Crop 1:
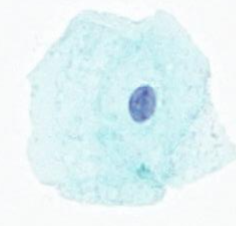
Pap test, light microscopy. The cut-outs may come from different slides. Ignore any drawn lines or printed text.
This shows intermediate squamous cell(s).
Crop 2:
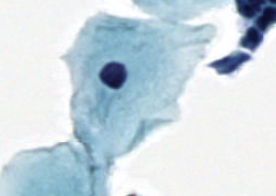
Read as intermediate squamous cell(s).
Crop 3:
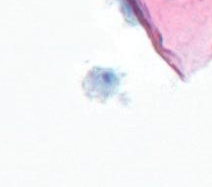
The finding here is Trichomonas vaginalis.
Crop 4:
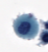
Parabasal cell(s).
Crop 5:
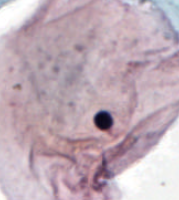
Superficial squamous cell(s).